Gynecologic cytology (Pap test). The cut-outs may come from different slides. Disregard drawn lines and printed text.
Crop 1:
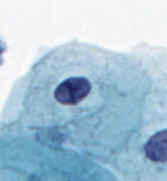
Interpretation: intermediate squamous cell(s).
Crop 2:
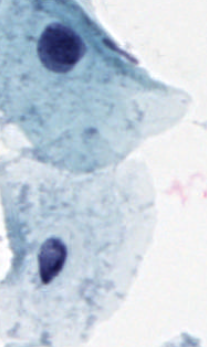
Interpretation: intermediate squamous cell(s).
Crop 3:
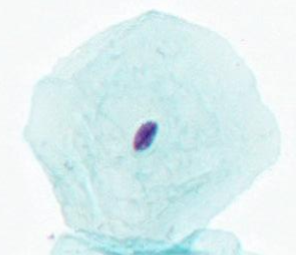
Interpretation: intermediate squamous cell(s).
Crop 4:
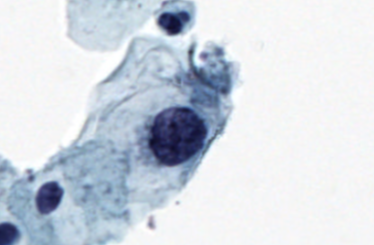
Read as atypical squamous cells of undetermined significance (ASC-US).
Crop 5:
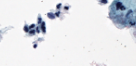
Read as neutrophil(s).
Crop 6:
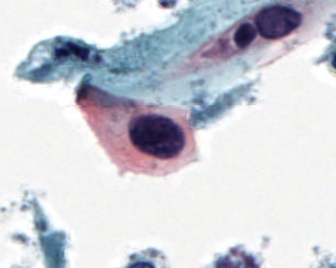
Squamous cell carcinoma (SCC).
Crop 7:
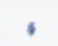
This shows Trichomonas vaginalis.
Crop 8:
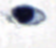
Read as lymphocyte(s).